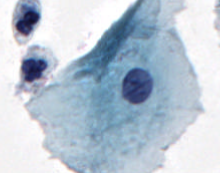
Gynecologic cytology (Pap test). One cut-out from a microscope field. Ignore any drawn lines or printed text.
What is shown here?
Interpretation: intermediate squamous cell(s).